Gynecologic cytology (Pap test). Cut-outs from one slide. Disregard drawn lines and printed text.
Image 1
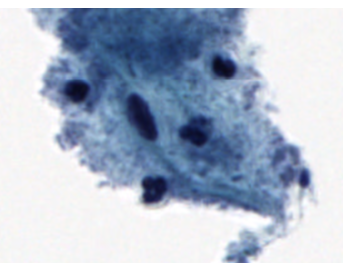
Finding: superficial squamous cell(s)
Category: normal cellular component
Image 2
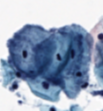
Finding: shift in flora suggestive of bacterial vaginosis
Category: organism
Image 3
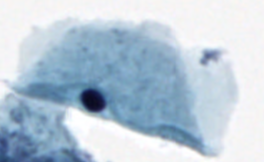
Finding: superficial squamous cell(s)
Category: normal cellular component
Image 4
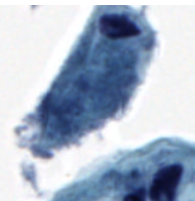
Finding: shift in flora suggestive of bacterial vaginosis
Category: organism
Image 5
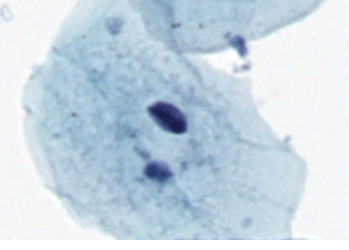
Finding: intermediate squamous cell(s)
Category: normal cellular component
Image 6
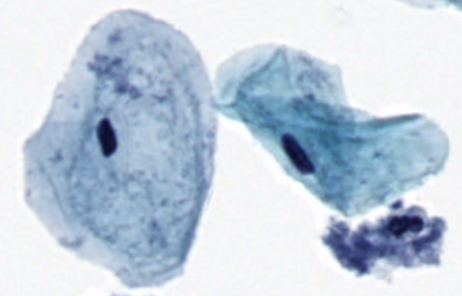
Finding: superficial squamous cell(s)
Category: normal cellular component
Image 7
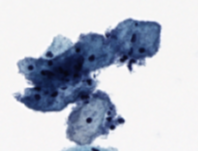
Finding: shift in flora suggestive of bacterial vaginosis
Category: organism
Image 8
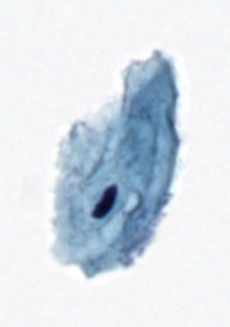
Finding: superficial squamous cell(s)
Category: normal cellular component